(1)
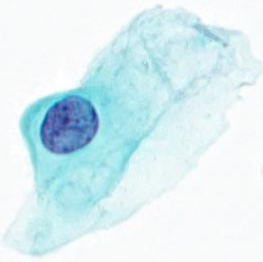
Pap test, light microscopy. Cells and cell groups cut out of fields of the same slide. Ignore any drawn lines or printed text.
This shows ASC-US.
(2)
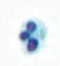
This shows polymorphonuclear neutrophil(s).
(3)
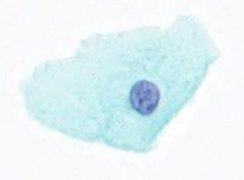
This shows intermediate squamous cell(s).
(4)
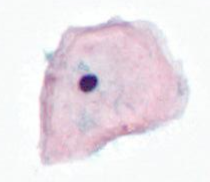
The finding here is superficial squamous cell(s).
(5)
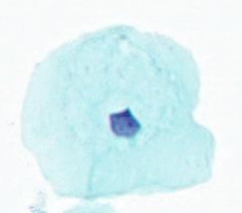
Intermediate squamous cell(s).
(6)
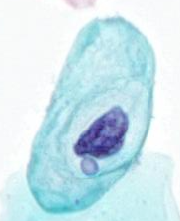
Low-grade squamous intraepithelial lesion (LSIL).
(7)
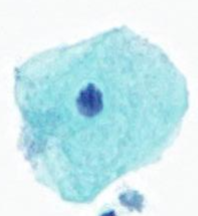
Intermediate squamous cell(s). Category: normal cellular component.
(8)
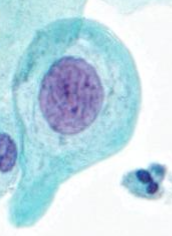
The finding here is atypical squamous cells, cannot exclude HSIL (ASC-H).